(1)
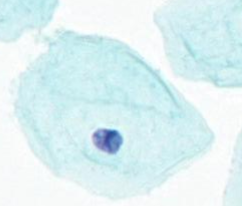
Cervical cytology, Papanicolaou stain.
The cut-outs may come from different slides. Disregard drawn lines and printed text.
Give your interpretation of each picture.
Seen here: intermediate squamous cell(s) (category: normal cellular component).
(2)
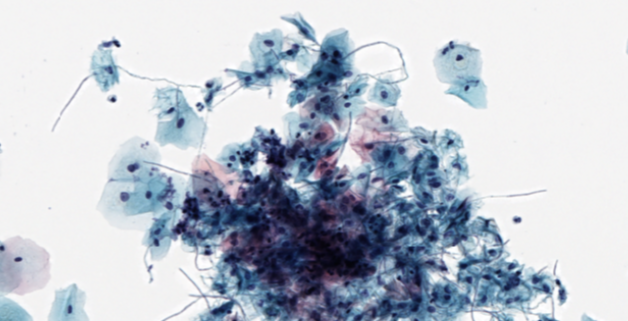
Interpretation: Candida spp.
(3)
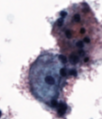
Read as shift in flora suggestive of bacterial vaginosis.
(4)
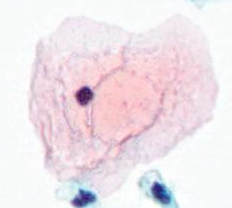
Interpretation: superficial squamous cell(s).
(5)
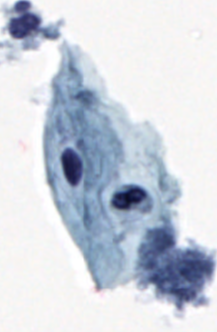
Seen here: superficial squamous cell(s) (category: normal cellular component).